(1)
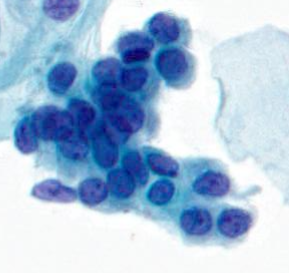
Cervical Pap test under the microscope.
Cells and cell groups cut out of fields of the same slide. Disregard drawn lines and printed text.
The finding here is endocervical glandular cell(s).
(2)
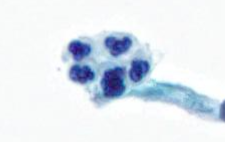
Interpretation: neutrophil(s).
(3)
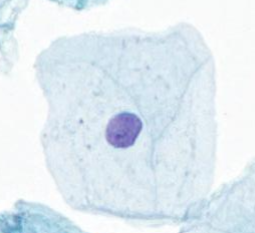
Intermediate squamous cell(s).